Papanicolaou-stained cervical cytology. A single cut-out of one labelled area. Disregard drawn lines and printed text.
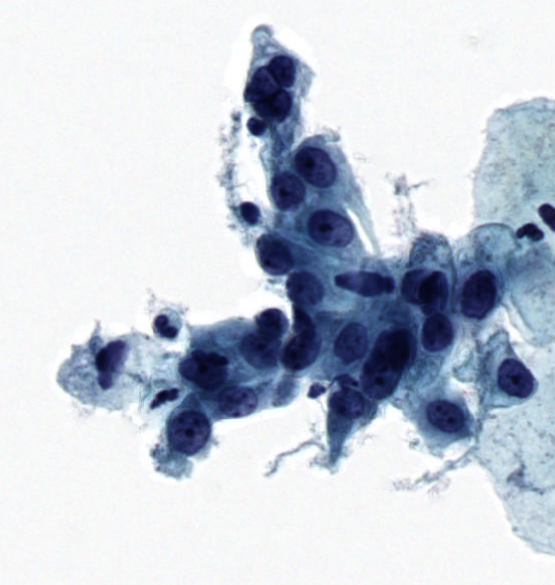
Finding: HSIL
Category: epithelial cell abnormality, squamous